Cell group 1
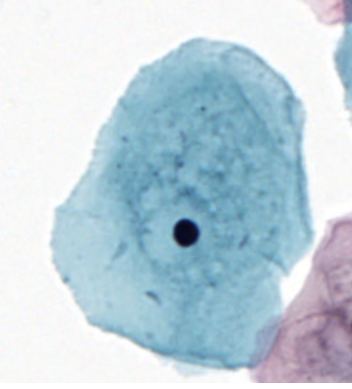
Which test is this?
Papanicolaou-stained cervical cytology.
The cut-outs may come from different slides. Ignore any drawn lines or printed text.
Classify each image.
Superficial squamous cell(s). Category: normal cellular component.
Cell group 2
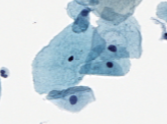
This shows intermediate squamous cell(s).
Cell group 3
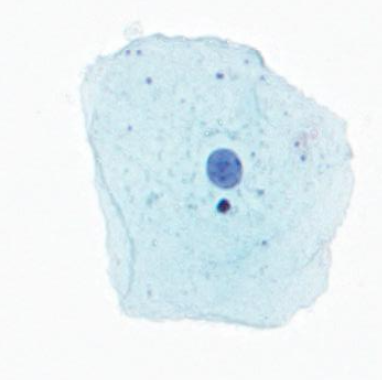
Intermediate squamous cell(s). Category: normal cellular component.
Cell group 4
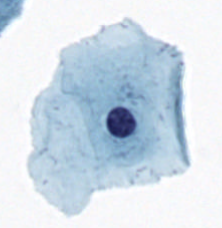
Interpretation: intermediate squamous cell(s).
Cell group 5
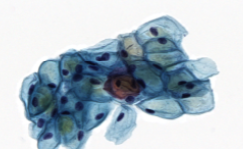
This shows atypical squamous cells of undetermined significance (ASC-US).